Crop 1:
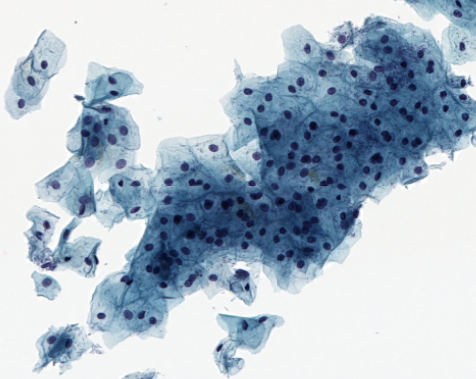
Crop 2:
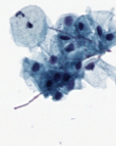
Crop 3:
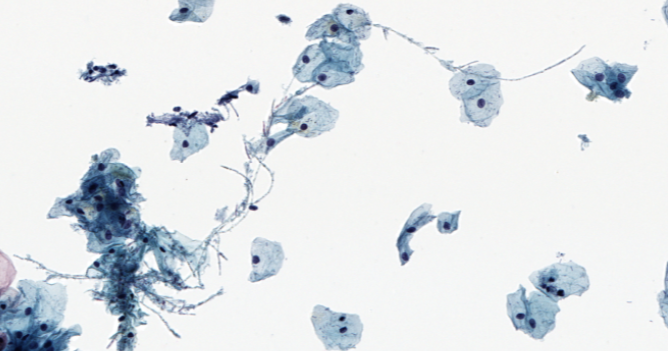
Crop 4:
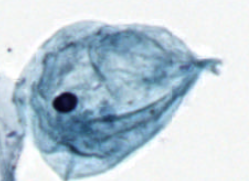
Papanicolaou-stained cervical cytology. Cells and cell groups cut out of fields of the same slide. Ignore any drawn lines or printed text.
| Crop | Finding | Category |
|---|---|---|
| 1 | intermediate squamous cell(s) | normal cellular component |
| 2 | Candida spp. | organism |
| 3 | Candida spp. | organism |
| 4 | intermediate squamous cell(s) | normal cellular component |